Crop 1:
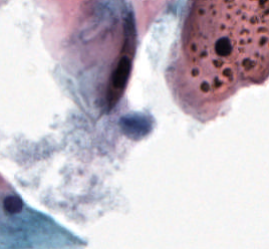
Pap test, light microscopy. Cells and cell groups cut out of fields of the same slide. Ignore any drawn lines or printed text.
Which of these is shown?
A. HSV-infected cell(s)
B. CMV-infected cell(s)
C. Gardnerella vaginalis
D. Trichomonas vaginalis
D. Trichomonas vaginalis
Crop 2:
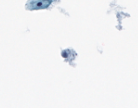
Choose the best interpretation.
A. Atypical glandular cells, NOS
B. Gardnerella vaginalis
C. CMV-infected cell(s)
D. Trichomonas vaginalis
D. Trichomonas vaginalis
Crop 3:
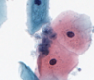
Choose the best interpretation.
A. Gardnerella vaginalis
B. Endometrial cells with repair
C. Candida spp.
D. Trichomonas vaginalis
D. Trichomonas vaginalis